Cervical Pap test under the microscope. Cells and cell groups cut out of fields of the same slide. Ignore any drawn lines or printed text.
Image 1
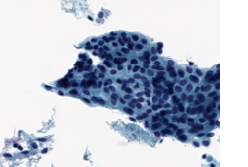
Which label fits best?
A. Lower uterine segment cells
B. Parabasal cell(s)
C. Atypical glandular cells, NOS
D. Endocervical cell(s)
B. Parabasal cell(s)
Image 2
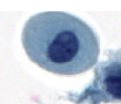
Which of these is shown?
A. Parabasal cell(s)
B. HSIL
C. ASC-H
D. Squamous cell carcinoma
A. Parabasal cell(s)
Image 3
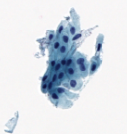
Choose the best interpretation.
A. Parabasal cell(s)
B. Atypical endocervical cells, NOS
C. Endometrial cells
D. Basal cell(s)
A. Parabasal cell(s)